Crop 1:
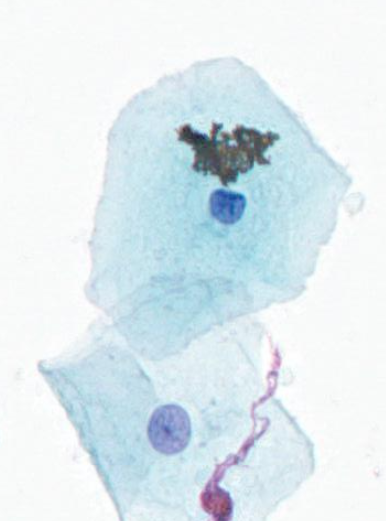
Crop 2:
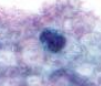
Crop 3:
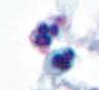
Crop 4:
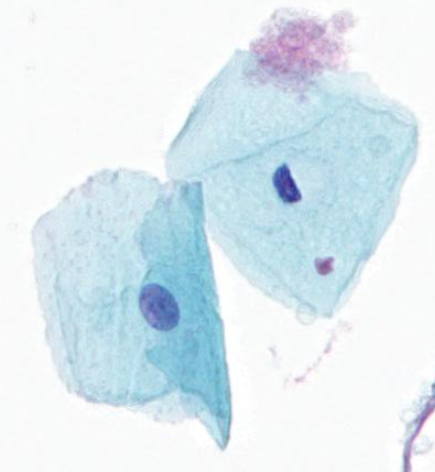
Cervical Pap test under the microscope.
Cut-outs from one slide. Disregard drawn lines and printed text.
{"crop_1": "intermediate squamous cell(s)", "crop_2": "neutrophil(s)", "crop_3": "neutrophil(s)", "crop_4": "intermediate squamous cell(s)"}